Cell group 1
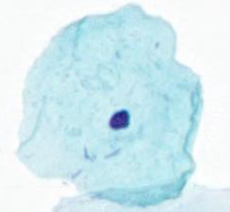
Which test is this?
Cervical Pap test under the microscope.
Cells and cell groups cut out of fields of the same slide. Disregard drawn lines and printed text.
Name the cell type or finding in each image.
The finding here is superficial squamous cell(s).
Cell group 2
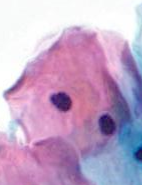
Superficial squamous cell(s).
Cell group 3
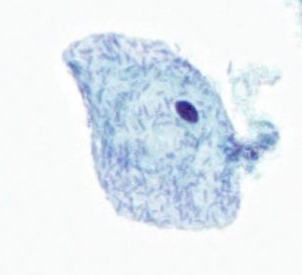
Interpretation: superficial squamous cell(s).
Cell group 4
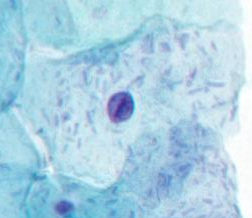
This shows intermediate squamous cell(s).
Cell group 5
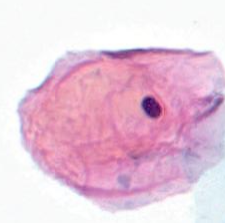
Superficial squamous cell(s). Category: normal cellular component.